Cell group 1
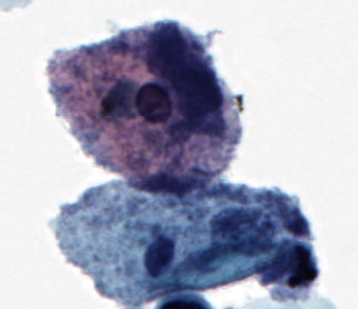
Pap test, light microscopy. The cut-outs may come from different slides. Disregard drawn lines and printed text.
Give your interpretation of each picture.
Seen here: Gardnerella vaginalis (category: organism).
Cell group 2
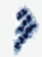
This shows polymorphonuclear neutrophil(s).
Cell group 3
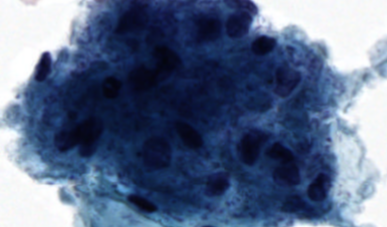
The finding here is parabasal cell(s).
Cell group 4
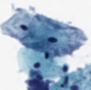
Interpretation: Gardnerella vaginalis.